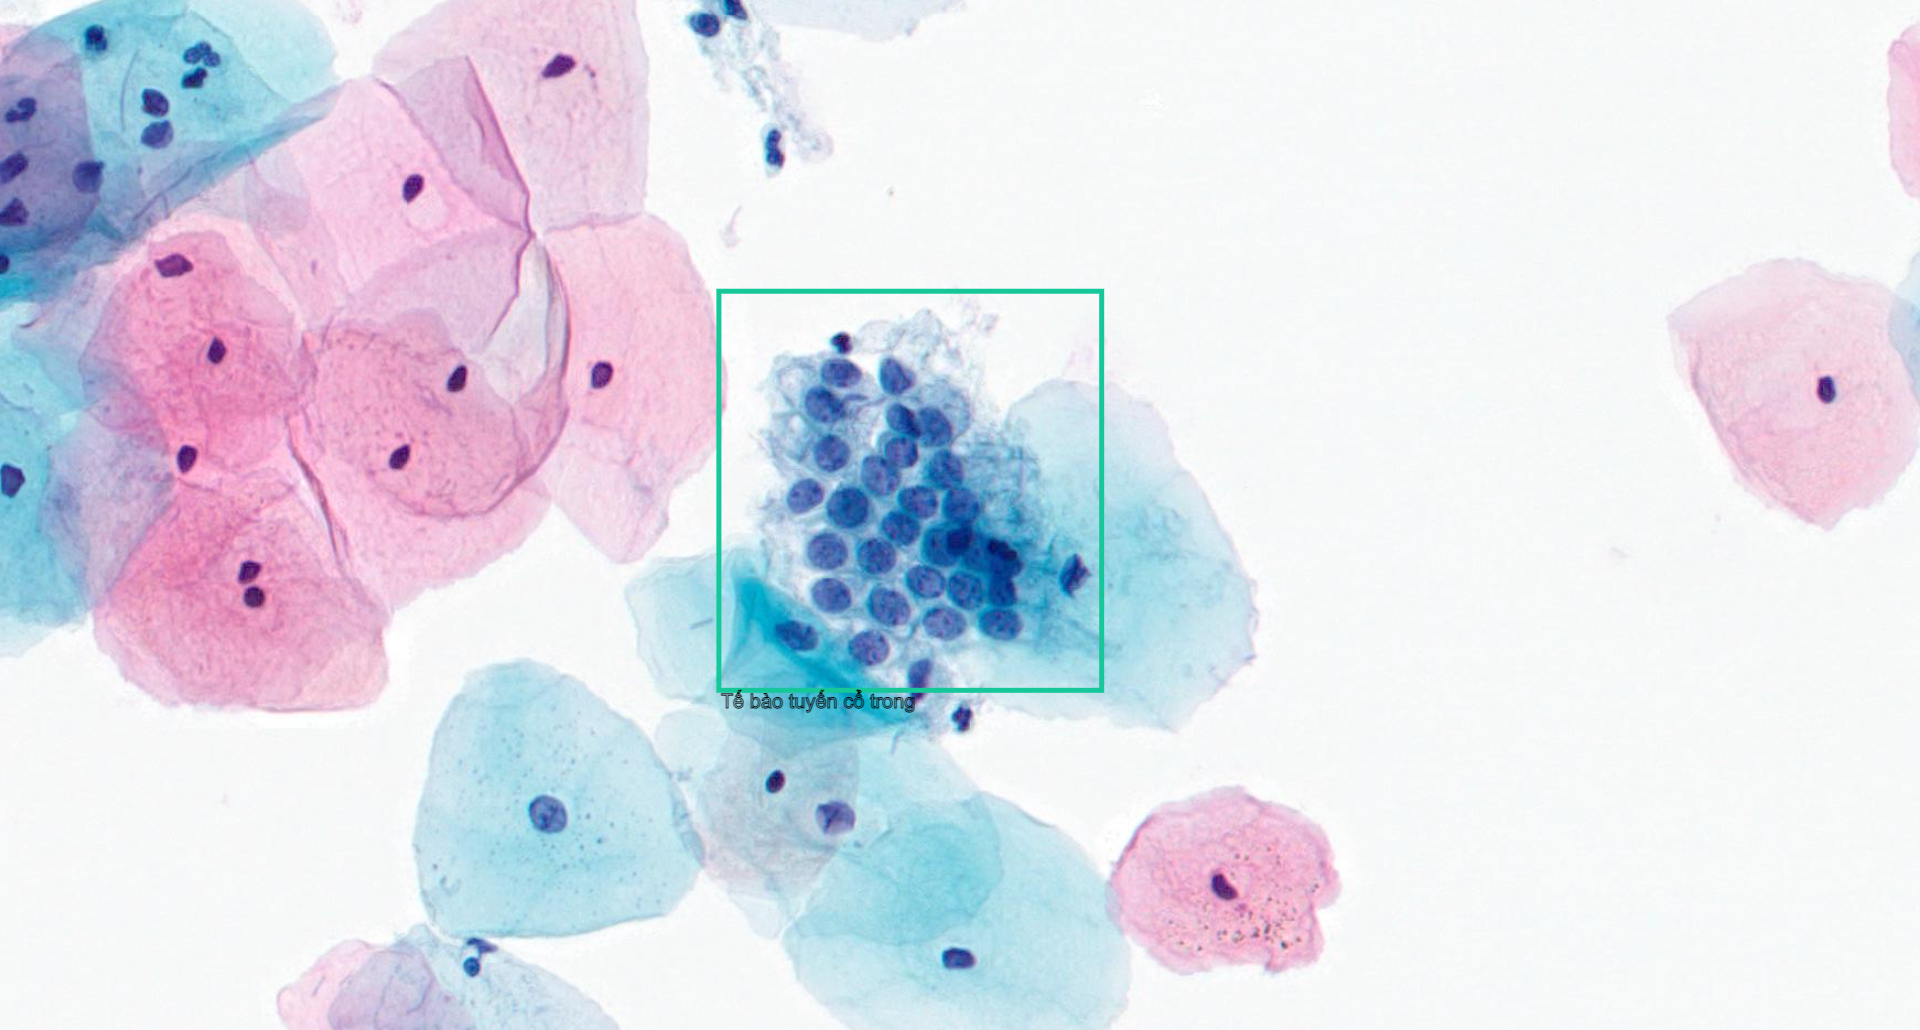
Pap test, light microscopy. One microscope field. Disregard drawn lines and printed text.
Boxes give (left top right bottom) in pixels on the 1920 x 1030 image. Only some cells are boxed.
- (719 291 1102 690): endocervical cell(s)
- (738 114 807 184): polymorphonuclear neutrophil(s)